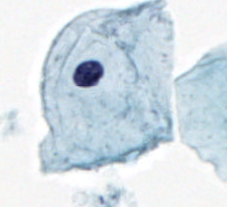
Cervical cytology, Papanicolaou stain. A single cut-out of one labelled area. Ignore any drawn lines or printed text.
Intermediate squamous cell(s). Category: normal cellular component.